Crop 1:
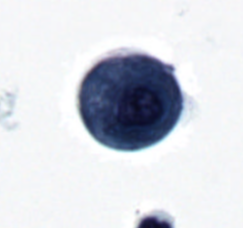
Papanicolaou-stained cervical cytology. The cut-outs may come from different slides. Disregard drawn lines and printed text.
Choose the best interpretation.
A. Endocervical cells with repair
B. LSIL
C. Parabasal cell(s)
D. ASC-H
C. Parabasal cell(s)
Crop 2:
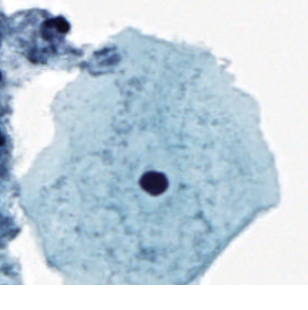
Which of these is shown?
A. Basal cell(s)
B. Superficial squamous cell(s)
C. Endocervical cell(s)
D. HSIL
B. Superficial squamous cell(s)
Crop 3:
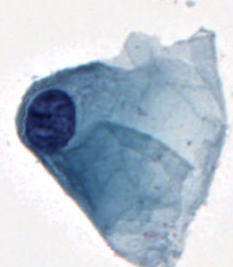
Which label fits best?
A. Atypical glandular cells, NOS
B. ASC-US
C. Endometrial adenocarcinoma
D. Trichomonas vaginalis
B. ASC-US